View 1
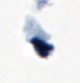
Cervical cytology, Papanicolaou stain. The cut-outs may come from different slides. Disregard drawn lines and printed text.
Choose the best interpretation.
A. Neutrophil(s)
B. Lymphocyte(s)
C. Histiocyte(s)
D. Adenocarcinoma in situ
A. Neutrophil(s)
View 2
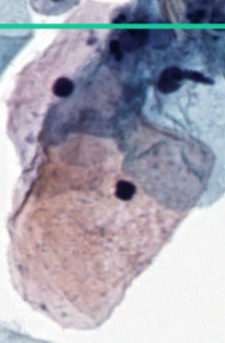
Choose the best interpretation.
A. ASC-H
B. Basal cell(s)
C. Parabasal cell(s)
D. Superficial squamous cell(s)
D. Superficial squamous cell(s)